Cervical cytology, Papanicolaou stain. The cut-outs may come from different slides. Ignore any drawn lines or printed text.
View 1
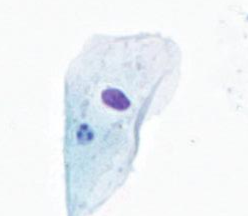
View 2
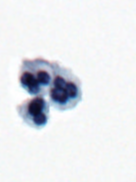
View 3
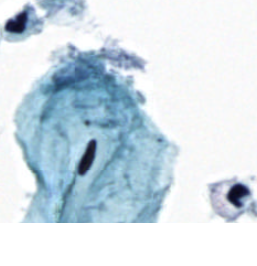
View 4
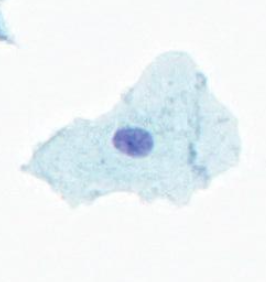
{"view_1": "intermediate squamous cell(s)", "view_2": "neutrophil(s)", "view_3": "superficial squamous cell(s)", "view_4": "intermediate squamous cell(s)"}